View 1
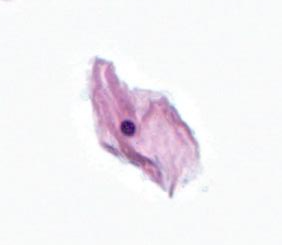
Pap test, light microscopy.
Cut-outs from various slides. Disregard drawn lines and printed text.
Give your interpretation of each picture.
Seen here: superficial squamous cell(s) (category: normal cellular component).
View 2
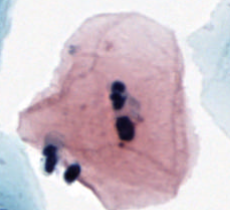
The finding here is superficial squamous cell(s).
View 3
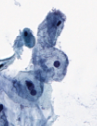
Interpretation: Gardnerella vaginalis (shift in flora suggestive of bacterial vaginosis).
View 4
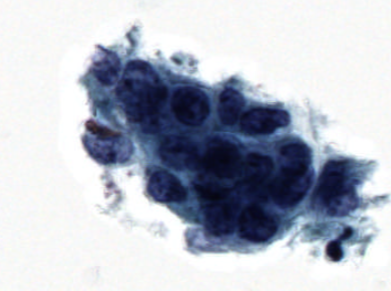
Interpretation: atypical glandular cells, NOS.
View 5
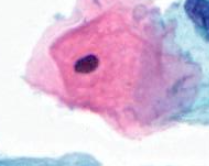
Read as superficial squamous cell(s).
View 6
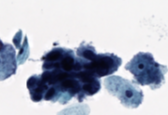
HSIL. Category: epithelial cell abnormality, squamous.